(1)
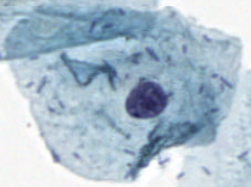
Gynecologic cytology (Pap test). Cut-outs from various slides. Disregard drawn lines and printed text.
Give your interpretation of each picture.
Intermediate squamous cell(s).
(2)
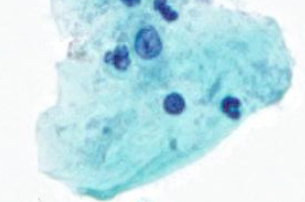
Intermediate squamous cell(s).
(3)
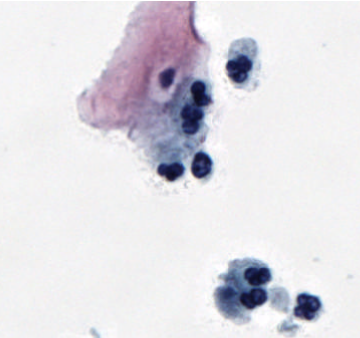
This shows squamous cell(s) with a perinuclear halo.
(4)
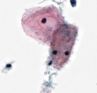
Read as superficial squamous cell(s).
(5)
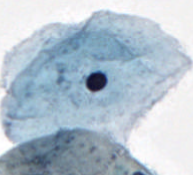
Seen here: superficial squamous cell(s) (category: normal cellular component).
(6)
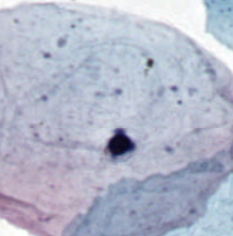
Superficial squamous cell(s).